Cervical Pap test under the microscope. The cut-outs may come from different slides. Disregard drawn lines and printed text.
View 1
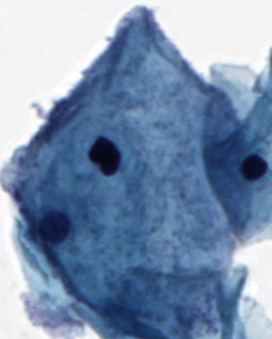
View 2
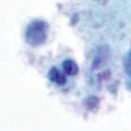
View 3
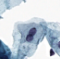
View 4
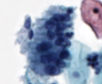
View 1: superficial squamous cell(s)
View 2: Trichomonas vaginalis
View 3: intermediate squamous cell(s)
View 4: endocervical glandular cell(s)